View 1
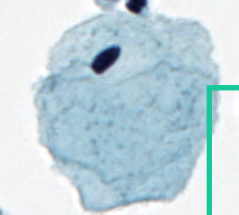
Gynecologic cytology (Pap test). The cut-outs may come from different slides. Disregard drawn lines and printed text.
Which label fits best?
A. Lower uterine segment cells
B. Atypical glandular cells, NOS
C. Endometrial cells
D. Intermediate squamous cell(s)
D. Intermediate squamous cell(s)
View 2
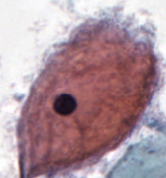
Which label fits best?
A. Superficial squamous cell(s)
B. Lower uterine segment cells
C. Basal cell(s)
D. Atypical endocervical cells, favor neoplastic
A. Superficial squamous cell(s)